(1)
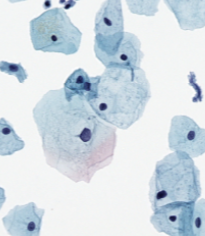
Papanicolaou-stained cervical cytology.
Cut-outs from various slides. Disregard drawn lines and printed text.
This shows intermediate squamous cell(s).
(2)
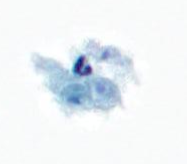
Trichomonas vaginalis. Category: organism.
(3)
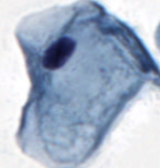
Superficial squamous cell(s).
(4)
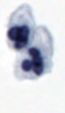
Interpretation: neutrophil(s).
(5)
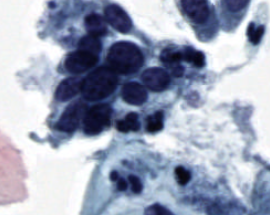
The finding here is atypical glandular cells, favor neoplastic (AGC-FN).